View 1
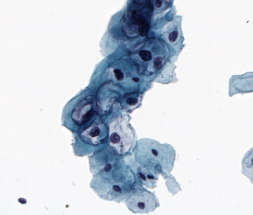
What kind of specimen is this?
Cervical Pap test under the microscope.
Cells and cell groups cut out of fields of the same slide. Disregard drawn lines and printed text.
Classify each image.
This shows low-grade squamous intraepithelial lesion (LSIL).
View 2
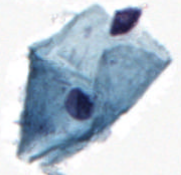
The finding here is intermediate squamous cell(s).
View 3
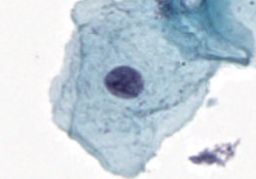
Seen here: intermediate squamous cell(s) (category: normal cellular component).
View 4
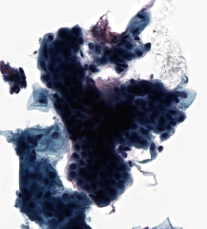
Low-grade squamous intraepithelial lesion (LSIL).
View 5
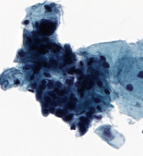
Seen here: HSIL (category: epithelial cell abnormality, squamous).
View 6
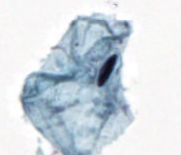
Superficial squamous cell(s). Category: normal cellular component.
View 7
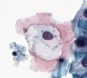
The finding here is squamous cell(s) with a perinuclear halo.
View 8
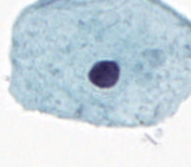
The finding here is superficial squamous cell(s).